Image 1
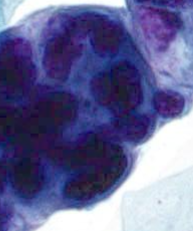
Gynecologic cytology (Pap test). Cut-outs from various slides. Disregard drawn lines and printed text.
Read as high-grade squamous intraepithelial lesion (HSIL).
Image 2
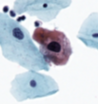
LSIL.
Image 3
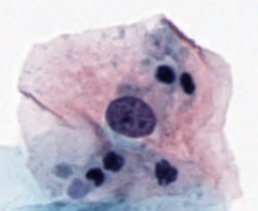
Seen here: squamous cell(s) with repair (category: non-neoplastic finding).
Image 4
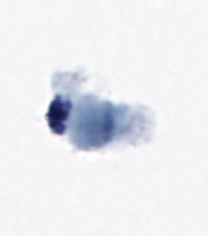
This shows Trichomonas vaginalis.
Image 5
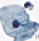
This shows intermediate squamous cell(s).
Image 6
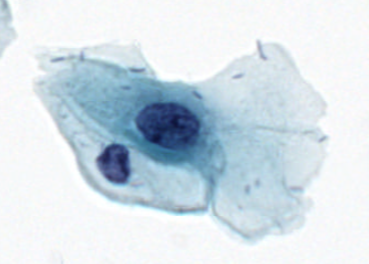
Seen here: LSIL (category: epithelial cell abnormality, squamous).